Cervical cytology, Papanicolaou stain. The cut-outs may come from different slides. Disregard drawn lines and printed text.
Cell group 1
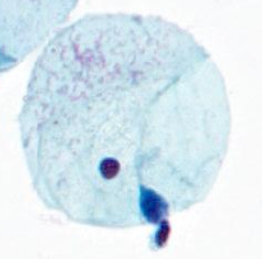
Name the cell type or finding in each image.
Superficial squamous cell(s). Category: normal cellular component.
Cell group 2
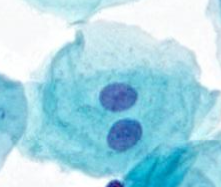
Intermediate squamous cell(s). Category: normal cellular component.
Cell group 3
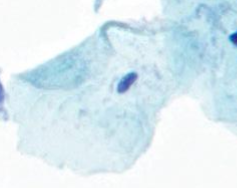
The finding here is intermediate squamous cell(s).
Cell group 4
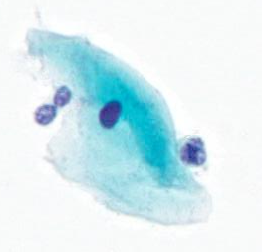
The finding here is superficial squamous cell(s).
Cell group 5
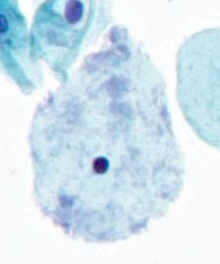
Seen here: Gardnerella vaginalis (category: organism).
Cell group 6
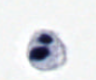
The finding here is polymorphonuclear neutrophil(s).
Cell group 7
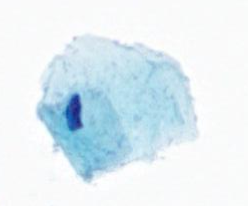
Intermediate squamous cell(s). Category: normal cellular component.
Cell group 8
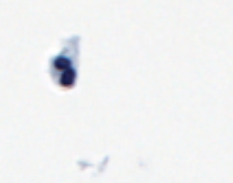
The finding here is polymorphonuclear neutrophil(s).